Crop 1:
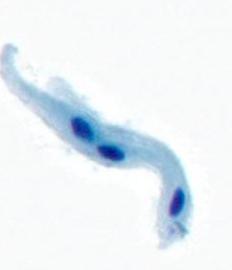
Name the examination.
Cervical Pap test under the microscope.
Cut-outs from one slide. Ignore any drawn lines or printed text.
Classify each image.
This shows squamous metaplasia.
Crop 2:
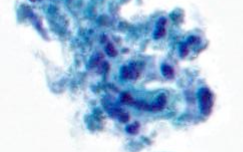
Read as polymorphonuclear neutrophil(s).
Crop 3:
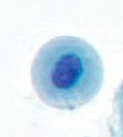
Parabasal cell(s).
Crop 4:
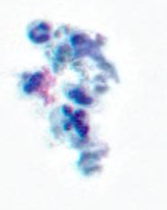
The finding here is polymorphonuclear neutrophil(s).
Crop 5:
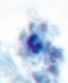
This shows polymorphonuclear neutrophil(s).
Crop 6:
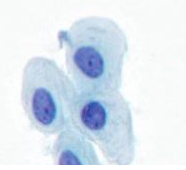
Squamous metaplasia. Category: non-neoplastic finding.
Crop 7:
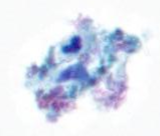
Interpretation: polymorphonuclear neutrophil(s).
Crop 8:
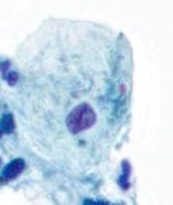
Seen here: intermediate squamous cell(s) (category: normal cellular component).